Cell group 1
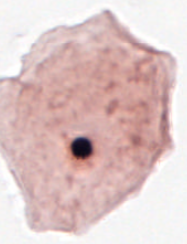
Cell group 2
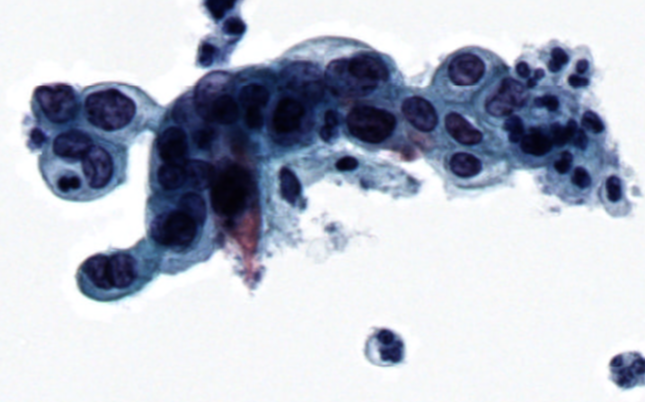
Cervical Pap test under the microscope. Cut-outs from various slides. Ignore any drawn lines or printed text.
Cell group 1: superficial squamous cell(s)
Cell group 2: high-grade squamous intraepithelial lesion (HSIL)